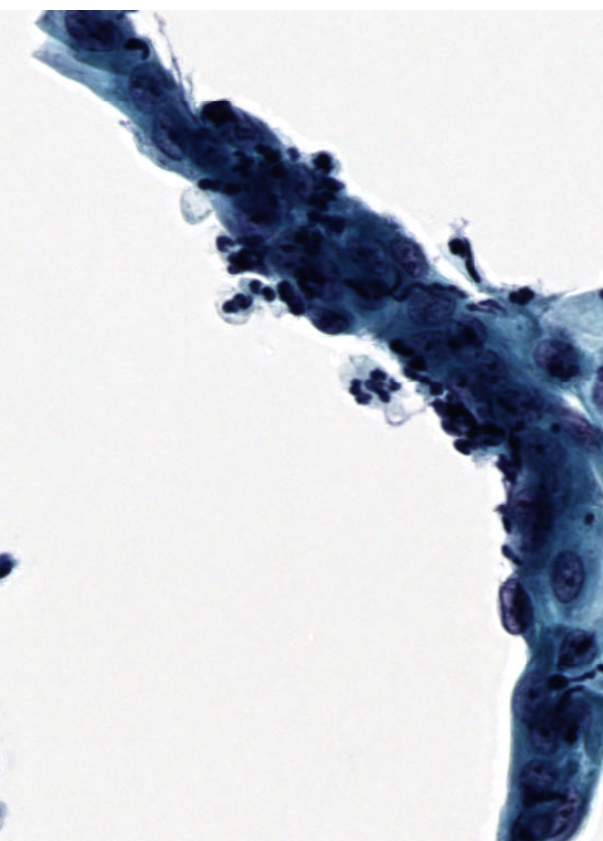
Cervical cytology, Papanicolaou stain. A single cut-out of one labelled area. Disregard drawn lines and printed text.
The finding here is squamous cell(s) with repair.